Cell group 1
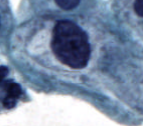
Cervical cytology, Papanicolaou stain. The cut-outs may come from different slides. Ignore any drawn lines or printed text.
Read as LSIL.
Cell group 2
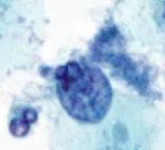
Read as LSIL.
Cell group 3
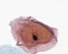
This shows superficial squamous cell(s).